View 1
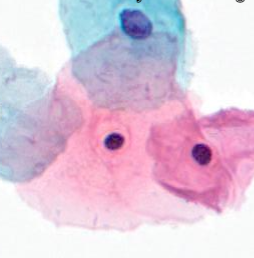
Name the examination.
Papanicolaou-stained cervical cytology.
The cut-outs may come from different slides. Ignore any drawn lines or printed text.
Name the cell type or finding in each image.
Interpretation: superficial squamous cell(s).
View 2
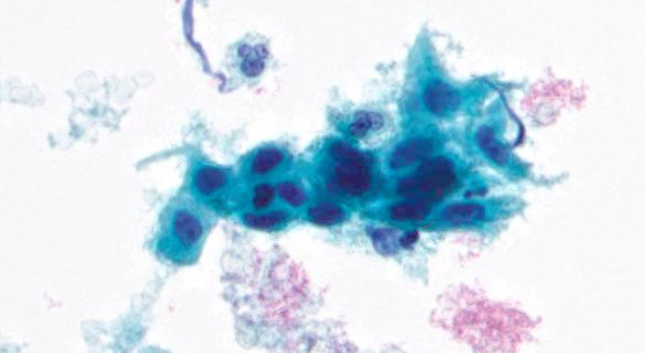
Interpretation: atypical endocervical cells, favor neoplastic.